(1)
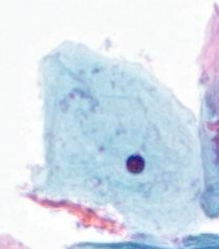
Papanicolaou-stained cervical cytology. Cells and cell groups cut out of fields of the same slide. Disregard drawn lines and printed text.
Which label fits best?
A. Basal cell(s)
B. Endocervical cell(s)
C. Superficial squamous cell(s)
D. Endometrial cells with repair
C. Superficial squamous cell(s)
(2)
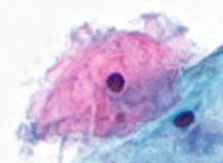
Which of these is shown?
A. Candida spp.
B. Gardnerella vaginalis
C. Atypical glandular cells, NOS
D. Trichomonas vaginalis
B. Gardnerella vaginalis
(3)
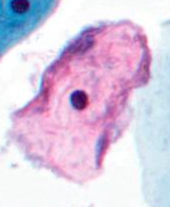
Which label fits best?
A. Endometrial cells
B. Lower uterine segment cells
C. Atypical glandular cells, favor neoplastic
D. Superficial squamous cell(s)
D. Superficial squamous cell(s)